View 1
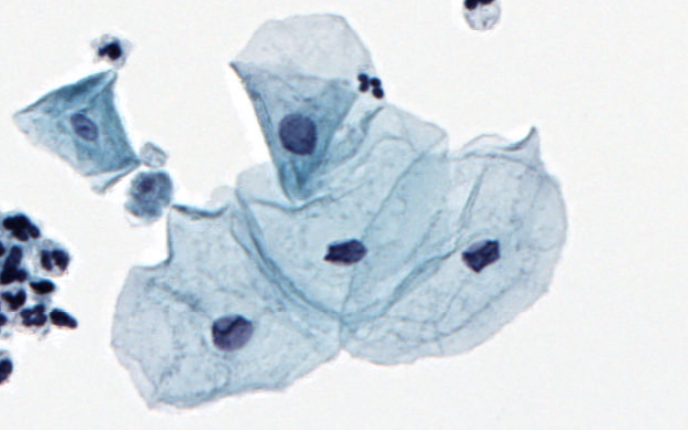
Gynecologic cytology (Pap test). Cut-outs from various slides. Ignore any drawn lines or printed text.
{"finding": "intermediate squamous cell(s)", "category": "normal cellular component"}
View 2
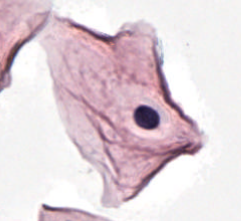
{"finding": "superficial squamous cell(s)", "category": "normal cellular component"}
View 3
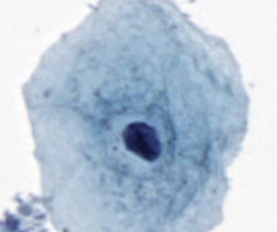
{"finding": "intermediate squamous cell(s)", "category": "normal cellular component"}
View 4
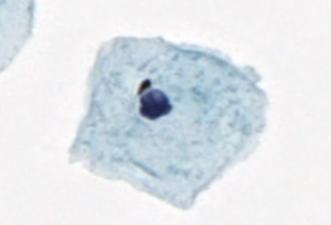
{"finding": "intermediate squamous cell(s)", "category": "normal cellular component"}
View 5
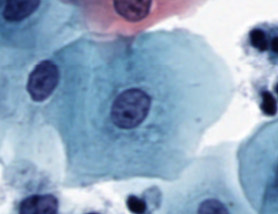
{"finding": "intermediate squamous cell(s)", "category": "normal cellular component"}